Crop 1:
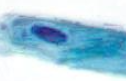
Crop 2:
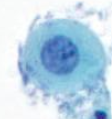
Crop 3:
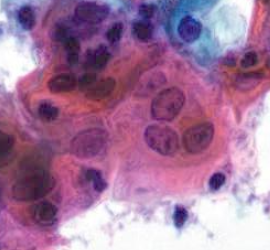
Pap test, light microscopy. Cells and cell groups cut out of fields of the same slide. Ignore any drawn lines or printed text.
Crop 1: squamous metaplasia
Crop 2: squamous metaplasia
Crop 3: keratotic change